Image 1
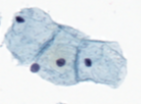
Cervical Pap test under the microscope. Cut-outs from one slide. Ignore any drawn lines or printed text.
This shows intermediate squamous cell(s).
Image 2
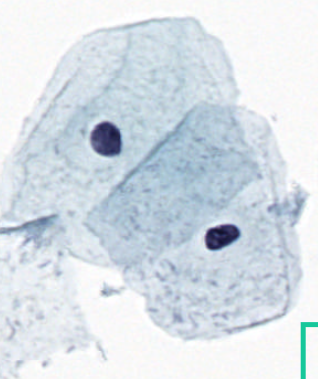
Interpretation: intermediate squamous cell(s).
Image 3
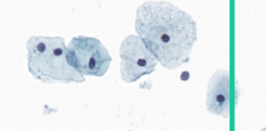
Interpretation: intermediate squamous cell(s).
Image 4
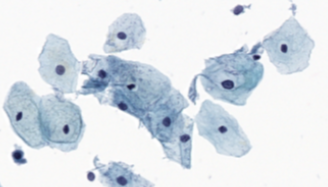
Intermediate squamous cell(s).
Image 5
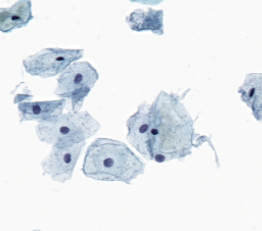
This shows intermediate squamous cell(s).
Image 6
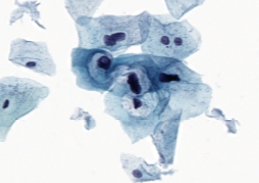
LSIL.